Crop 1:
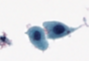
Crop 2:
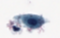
Pap test, light microscopy.
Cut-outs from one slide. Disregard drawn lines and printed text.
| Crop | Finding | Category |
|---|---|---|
| 1 | squamous metaplasia | non-neoplastic finding |
| 2 | basal cell(s) | normal cellular component |